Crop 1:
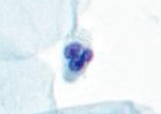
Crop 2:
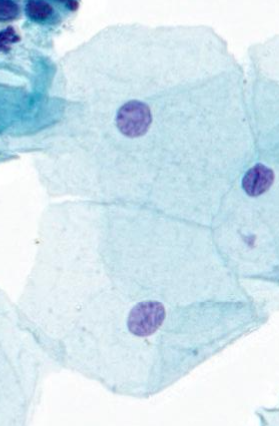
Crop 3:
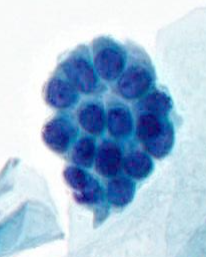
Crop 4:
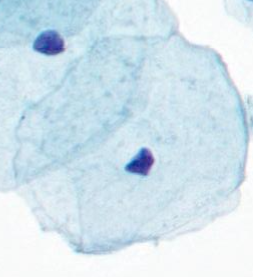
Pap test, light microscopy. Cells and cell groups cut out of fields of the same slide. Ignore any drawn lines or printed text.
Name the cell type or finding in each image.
Crop 1: neutrophil(s)
Crop 2: intermediate squamous cell(s)
Crop 3: endocervical cell(s)
Crop 4: superficial squamous cell(s)